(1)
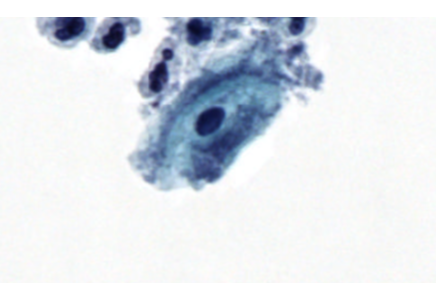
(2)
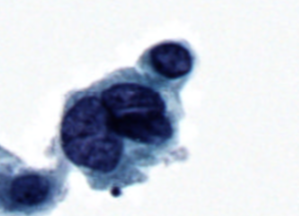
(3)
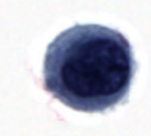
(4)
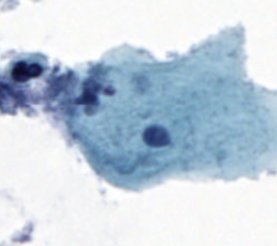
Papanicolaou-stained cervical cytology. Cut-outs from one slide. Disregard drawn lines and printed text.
Image 1: intermediate squamous cell(s)
Image 2: high-grade squamous intraepithelial lesion (HSIL)
Image 3: high-grade squamous intraepithelial lesion (HSIL)
Image 4: superficial squamous cell(s)